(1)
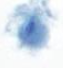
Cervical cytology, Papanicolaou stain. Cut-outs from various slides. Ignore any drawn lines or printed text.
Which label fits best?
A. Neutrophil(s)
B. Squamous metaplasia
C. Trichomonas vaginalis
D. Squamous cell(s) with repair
C. Trichomonas vaginalis
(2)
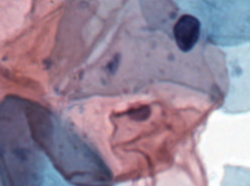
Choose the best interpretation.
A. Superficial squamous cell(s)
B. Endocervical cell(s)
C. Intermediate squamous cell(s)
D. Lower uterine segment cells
A. Superficial squamous cell(s)
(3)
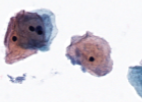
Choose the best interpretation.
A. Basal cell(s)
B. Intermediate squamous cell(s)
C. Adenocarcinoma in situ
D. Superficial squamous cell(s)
D. Superficial squamous cell(s)